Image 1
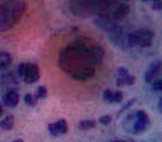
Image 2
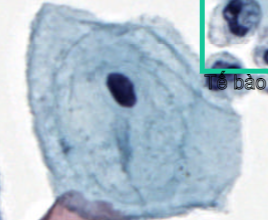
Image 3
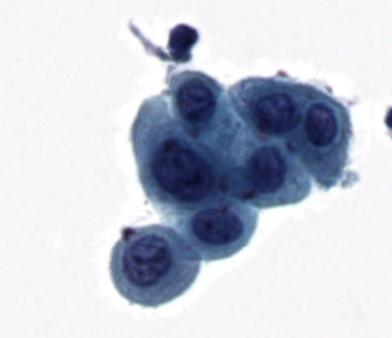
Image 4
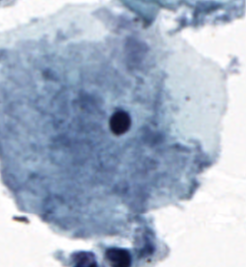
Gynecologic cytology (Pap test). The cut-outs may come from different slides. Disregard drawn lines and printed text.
{"image_1": "squamous cell carcinoma", "image_2": "intermediate squamous cell(s)", "image_3": "squamous metaplasia", "image_4": "Gardnerella vaginalis"}